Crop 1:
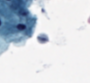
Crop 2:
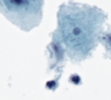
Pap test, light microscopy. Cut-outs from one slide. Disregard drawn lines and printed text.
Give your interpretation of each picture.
Crop 1: Trichomonas vaginalis
Crop 2: Trichomonas vaginalis